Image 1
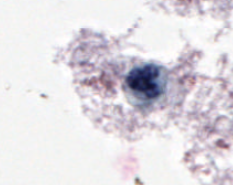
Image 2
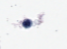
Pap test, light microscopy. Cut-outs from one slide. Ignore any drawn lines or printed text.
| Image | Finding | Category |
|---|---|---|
| 1 | neutrophil(s) | - |
| 2 | neutrophil(s) | - |